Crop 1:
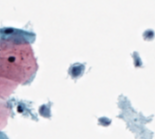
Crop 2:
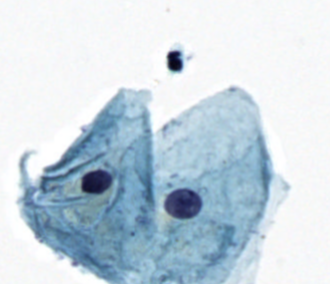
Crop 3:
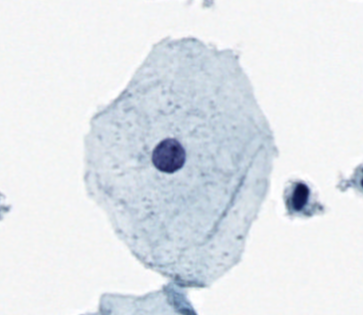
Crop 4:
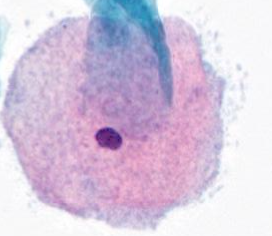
Cervical cytology, Papanicolaou stain.
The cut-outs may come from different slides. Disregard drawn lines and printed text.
Crop 1: Trichomonas vaginalis
Crop 2: intermediate squamous cell(s)
Crop 3: superficial squamous cell(s)
Crop 4: Gardnerella vaginalis (shift in flora suggestive of bacterial vaginosis)